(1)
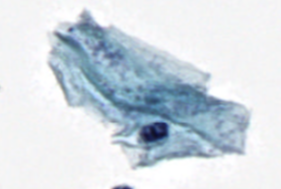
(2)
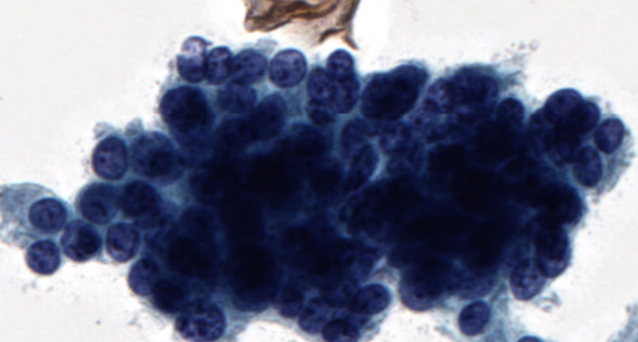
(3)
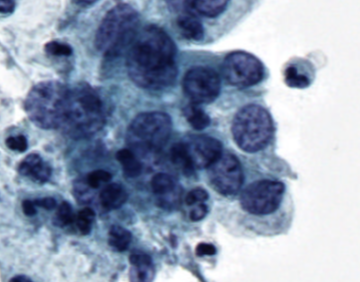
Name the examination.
Cervical Pap test under the microscope.
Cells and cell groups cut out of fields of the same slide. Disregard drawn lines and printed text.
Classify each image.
Image 1: superficial squamous cell(s)
Image 2: HSIL
Image 3: atypical squamous cells, cannot exclude HSIL (ASC-H)